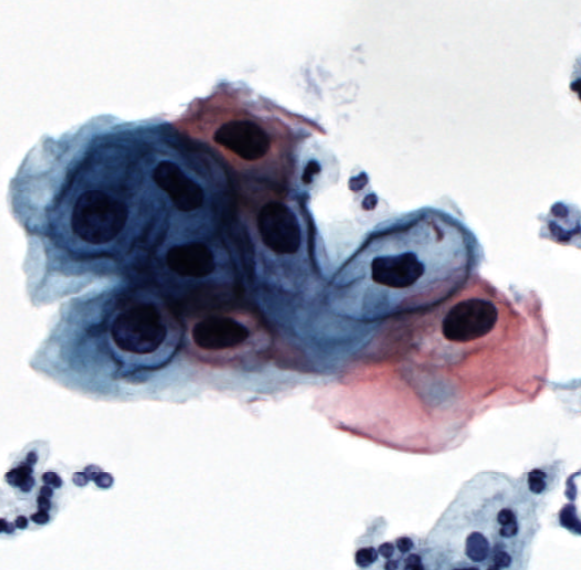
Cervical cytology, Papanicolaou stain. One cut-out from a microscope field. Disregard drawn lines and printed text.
Seen here: LSIL (category: epithelial cell abnormality, squamous).